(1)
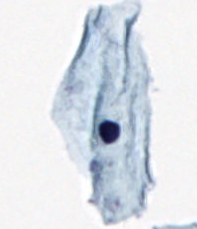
Pap test, light microscopy.
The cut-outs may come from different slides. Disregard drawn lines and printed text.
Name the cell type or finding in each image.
Read as intermediate squamous cell(s).
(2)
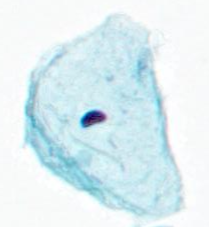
Superficial squamous cell(s).
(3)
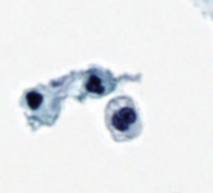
The finding here is neutrophil(s).
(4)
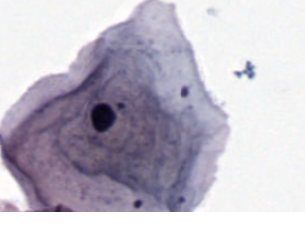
Superficial squamous cell(s). Category: normal cellular component.
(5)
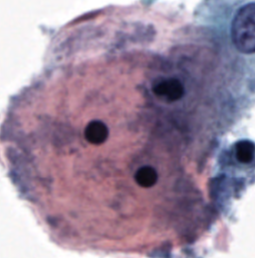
Seen here: Gardnerella vaginalis (shift in flora suggestive of bacterial vaginosis) (category: organism).
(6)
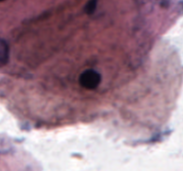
This shows superficial squamous cell(s).